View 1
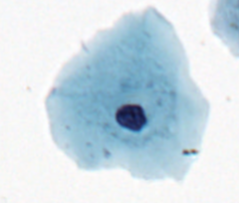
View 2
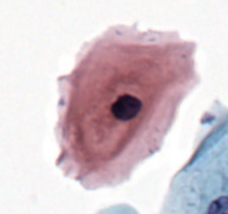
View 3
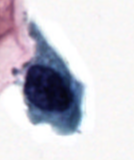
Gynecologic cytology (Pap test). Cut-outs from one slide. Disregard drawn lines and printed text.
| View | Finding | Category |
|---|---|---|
| 1 | superficial squamous cell(s) | normal cellular component |
| 2 | superficial squamous cell(s) | normal cellular component |
| 3 | high-grade squamous intraepithelial lesion (HSIL) | epithelial cell abnormality, squamous |